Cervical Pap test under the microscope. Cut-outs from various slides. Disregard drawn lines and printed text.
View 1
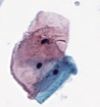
Interpretation: superficial squamous cell(s).
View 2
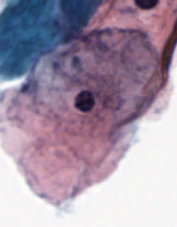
This shows superficial squamous cell(s).
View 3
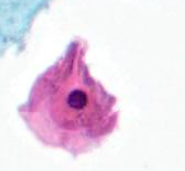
Superficial squamous cell(s).
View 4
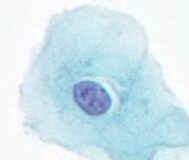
Interpretation: intermediate squamous cell(s).
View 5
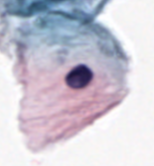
Superficial squamous cell(s).
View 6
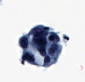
HSIL.